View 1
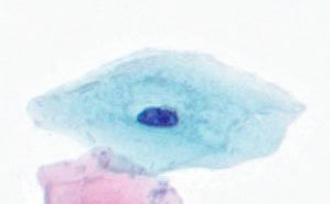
Pap test, light microscopy.
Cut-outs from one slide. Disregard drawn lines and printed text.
{"finding": "superficial squamous cell(s)", "category": "normal cellular component"}
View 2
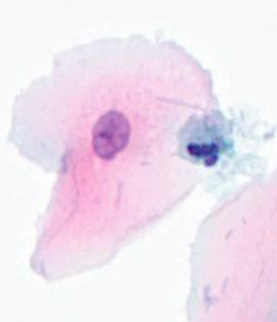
{"finding": "superficial squamous cell(s)", "category": "normal cellular component"}
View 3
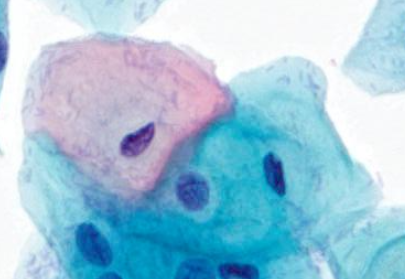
{"finding": "intermediate squamous cell(s)", "category": "normal cellular component"}
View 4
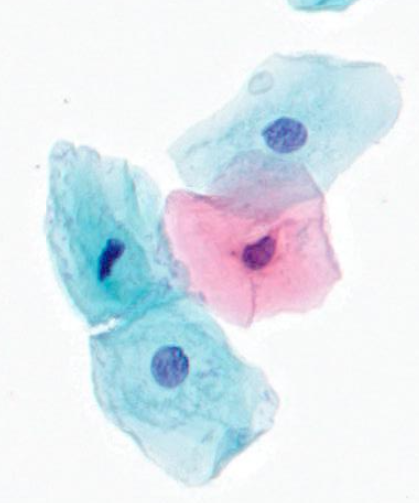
{"finding": "intermediate squamous cell(s)", "category": "normal cellular component"}